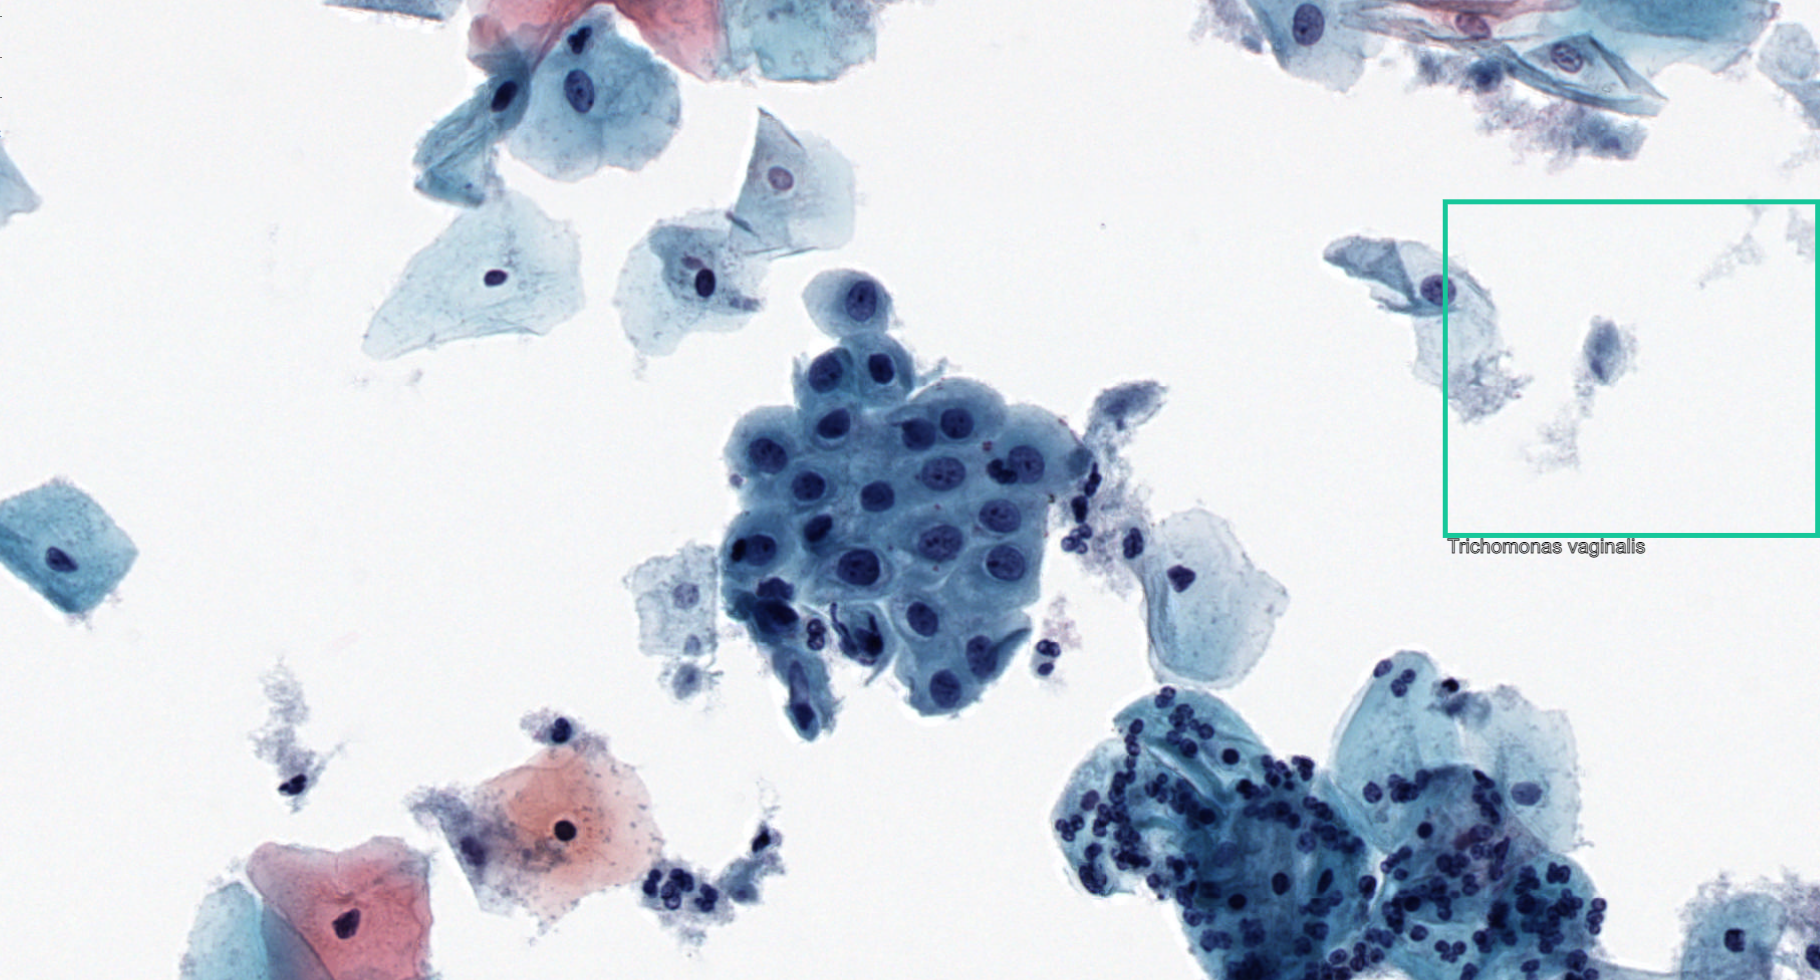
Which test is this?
Gynecologic cytology (Pap test).
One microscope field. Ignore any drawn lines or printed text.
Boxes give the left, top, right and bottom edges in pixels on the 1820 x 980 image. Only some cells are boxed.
1. Squamous metaplasia: left=636, top=254, right=1145, bottom=763
2. Trichomonas vaginalis: left=1445, top=202, right=1818, bottom=535